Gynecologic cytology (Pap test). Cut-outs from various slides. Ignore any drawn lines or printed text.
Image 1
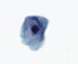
Finding: ASC-US
Category: epithelial cell abnormality, squamous
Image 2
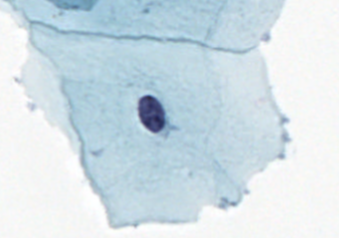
Finding: intermediate squamous cell(s)
Category: normal cellular component
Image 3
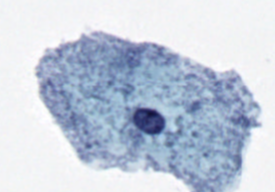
Finding: intermediate squamous cell(s)
Category: normal cellular component